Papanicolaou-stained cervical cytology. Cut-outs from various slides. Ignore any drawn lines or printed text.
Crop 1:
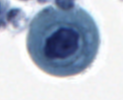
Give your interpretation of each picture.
This shows parabasal cell(s).
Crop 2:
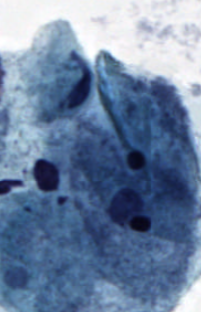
Intermediate squamous cell(s).
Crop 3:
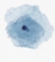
This shows intermediate squamous cell(s).
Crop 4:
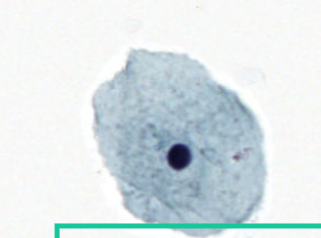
Seen here: intermediate squamous cell(s) (category: normal cellular component).
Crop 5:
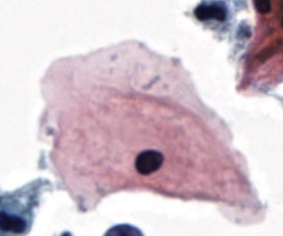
This shows superficial squamous cell(s).